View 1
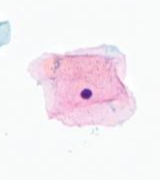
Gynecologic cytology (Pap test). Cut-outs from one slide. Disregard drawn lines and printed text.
This shows superficial squamous cell(s).
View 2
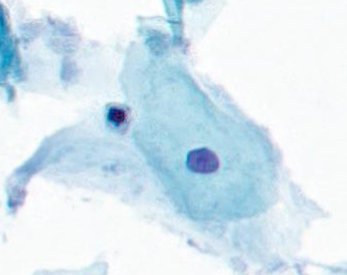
Seen here: intermediate squamous cell(s) (category: normal cellular component).
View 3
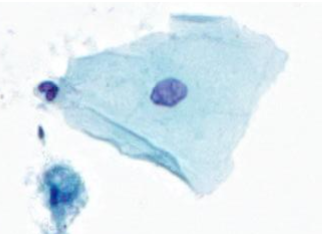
Intermediate squamous cell(s).
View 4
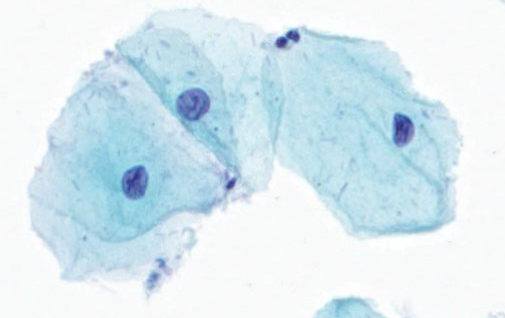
Intermediate squamous cell(s). Category: normal cellular component.
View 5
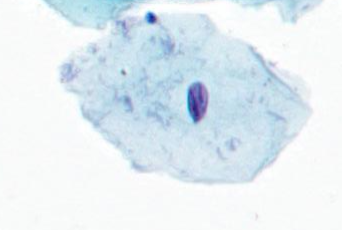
The finding here is intermediate squamous cell(s).
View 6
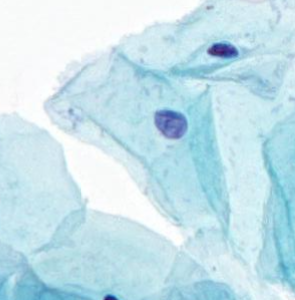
Read as intermediate squamous cell(s).